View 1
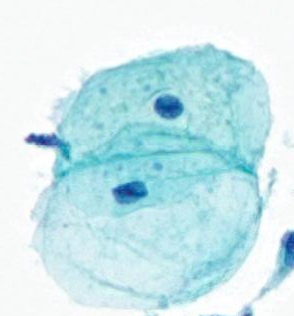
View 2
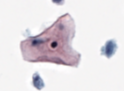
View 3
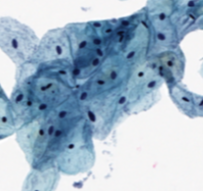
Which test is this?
Gynecologic cytology (Pap test).
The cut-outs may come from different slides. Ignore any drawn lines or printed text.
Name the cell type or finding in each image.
View 1: intermediate squamous cell(s)
View 2: squamous cell(s) with a perinuclear halo
View 3: superficial squamous cell(s)